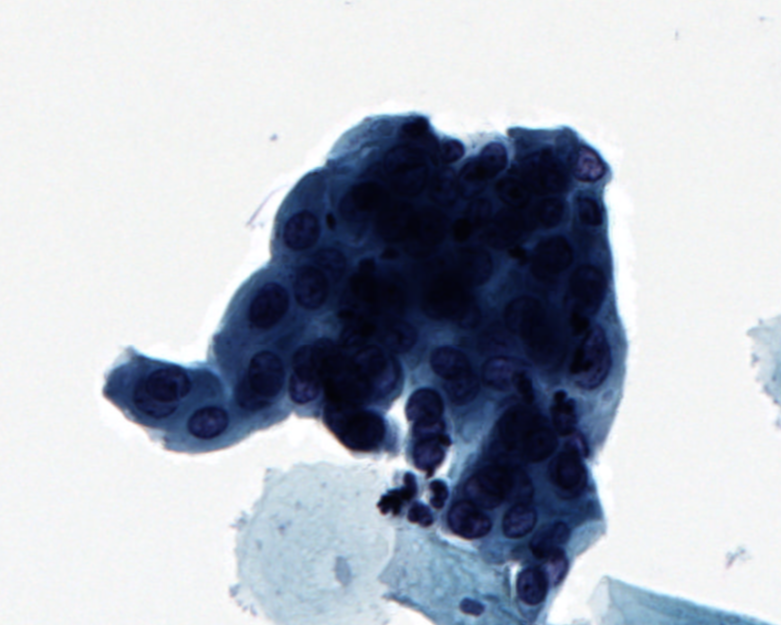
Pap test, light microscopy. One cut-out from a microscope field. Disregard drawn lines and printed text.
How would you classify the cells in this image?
The finding here is squamous metaplasia.